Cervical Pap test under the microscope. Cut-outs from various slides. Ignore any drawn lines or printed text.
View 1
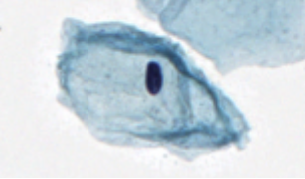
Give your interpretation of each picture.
Superficial squamous cell(s).
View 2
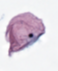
Interpretation: superficial squamous cell(s).
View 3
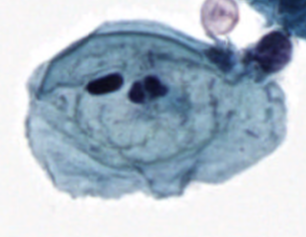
Seen here: superficial squamous cell(s) (category: normal cellular component).
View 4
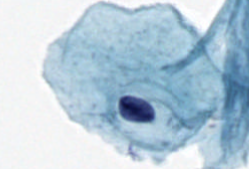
Read as intermediate squamous cell(s).
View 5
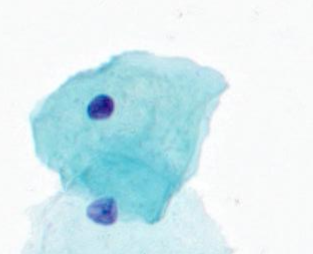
This shows superficial squamous cell(s).
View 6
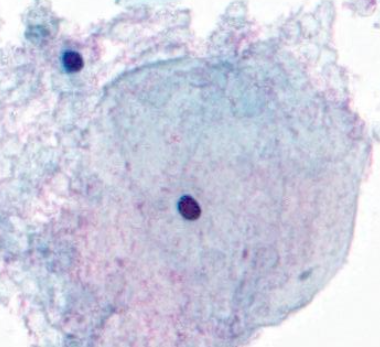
This shows superficial squamous cell(s).